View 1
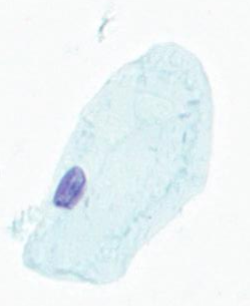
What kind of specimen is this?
Cervical Pap test under the microscope.
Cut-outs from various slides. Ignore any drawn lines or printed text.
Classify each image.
Interpretation: intermediate squamous cell(s).
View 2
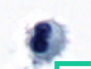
This shows neutrophil(s).
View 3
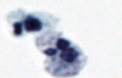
The finding here is neutrophil(s).
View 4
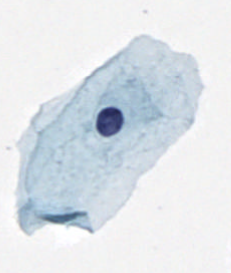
Interpretation: intermediate squamous cell(s).
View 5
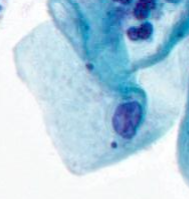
Intermediate squamous cell(s). Category: normal cellular component.
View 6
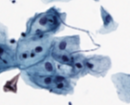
This shows Candida spp.
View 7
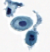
Parabasal cell(s). Category: normal cellular component.
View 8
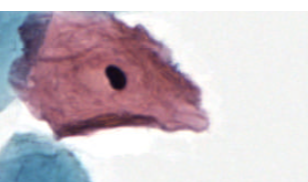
Read as superficial squamous cell(s).